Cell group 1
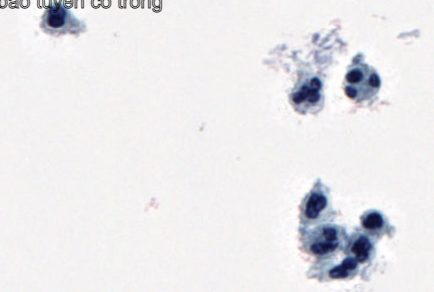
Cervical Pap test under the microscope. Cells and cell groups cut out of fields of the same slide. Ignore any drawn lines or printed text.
The finding here is polymorphonuclear neutrophil(s).
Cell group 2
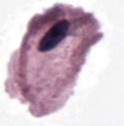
Squamous cell(s) with repair. Category: non-neoplastic finding.
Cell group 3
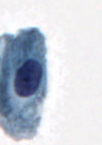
Squamous cell(s) with repair.
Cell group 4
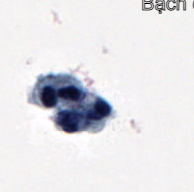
Interpretation: polymorphonuclear neutrophil(s).
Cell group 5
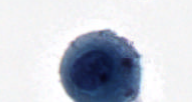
Parabasal cell(s).
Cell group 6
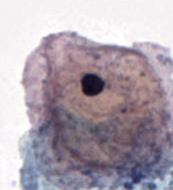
The finding here is superficial squamous cell(s).